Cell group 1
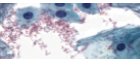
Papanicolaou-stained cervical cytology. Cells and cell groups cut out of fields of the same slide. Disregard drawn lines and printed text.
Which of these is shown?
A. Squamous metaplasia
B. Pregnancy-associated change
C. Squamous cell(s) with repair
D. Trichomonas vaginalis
A. Squamous metaplasia
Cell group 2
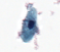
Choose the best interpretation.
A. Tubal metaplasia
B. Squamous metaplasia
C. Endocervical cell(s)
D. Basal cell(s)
B. Squamous metaplasia